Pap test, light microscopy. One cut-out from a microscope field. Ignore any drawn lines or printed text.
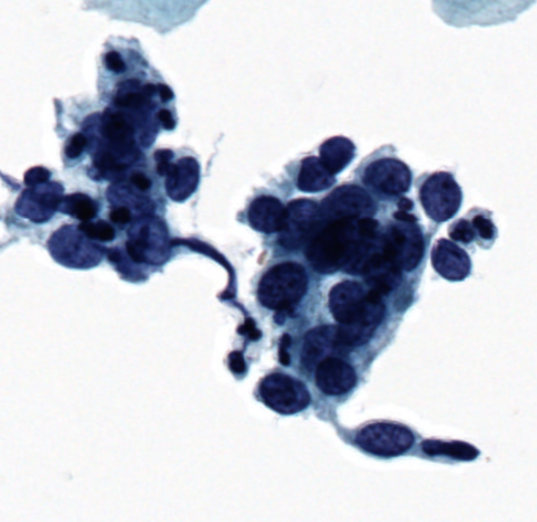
Finding: endocervical adenocarcinoma
Category: epithelial cell abnormality, glandular